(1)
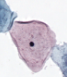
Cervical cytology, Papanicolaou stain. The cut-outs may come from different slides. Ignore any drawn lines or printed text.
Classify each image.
Superficial squamous cell(s). Category: normal cellular component.
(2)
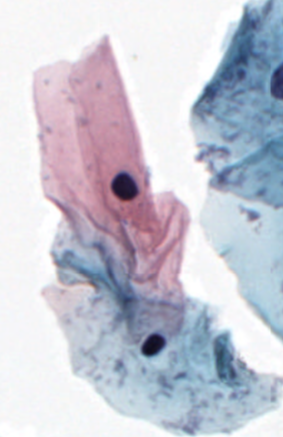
Seen here: superficial squamous cell(s) (category: normal cellular component).
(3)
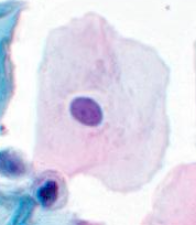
Read as intermediate squamous cell(s).
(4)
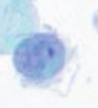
Read as lymphocyte(s).